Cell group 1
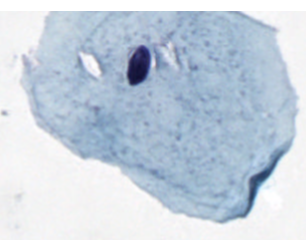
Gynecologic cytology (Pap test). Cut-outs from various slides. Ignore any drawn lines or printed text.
Finding: intermediate squamous cell(s)
Category: normal cellular component
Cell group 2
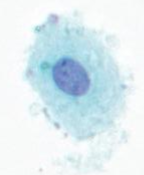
Finding: squamous metaplasia
Category: non-neoplastic finding
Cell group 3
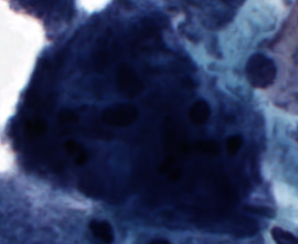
Finding: Gardnerella vaginalis (shift in flora suggestive of bacterial vaginosis)
Category: organism
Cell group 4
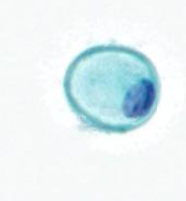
Finding: squamous metaplasia
Category: non-neoplastic finding
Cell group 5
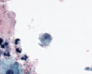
Finding: Trichomonas vaginalis
Category: organism